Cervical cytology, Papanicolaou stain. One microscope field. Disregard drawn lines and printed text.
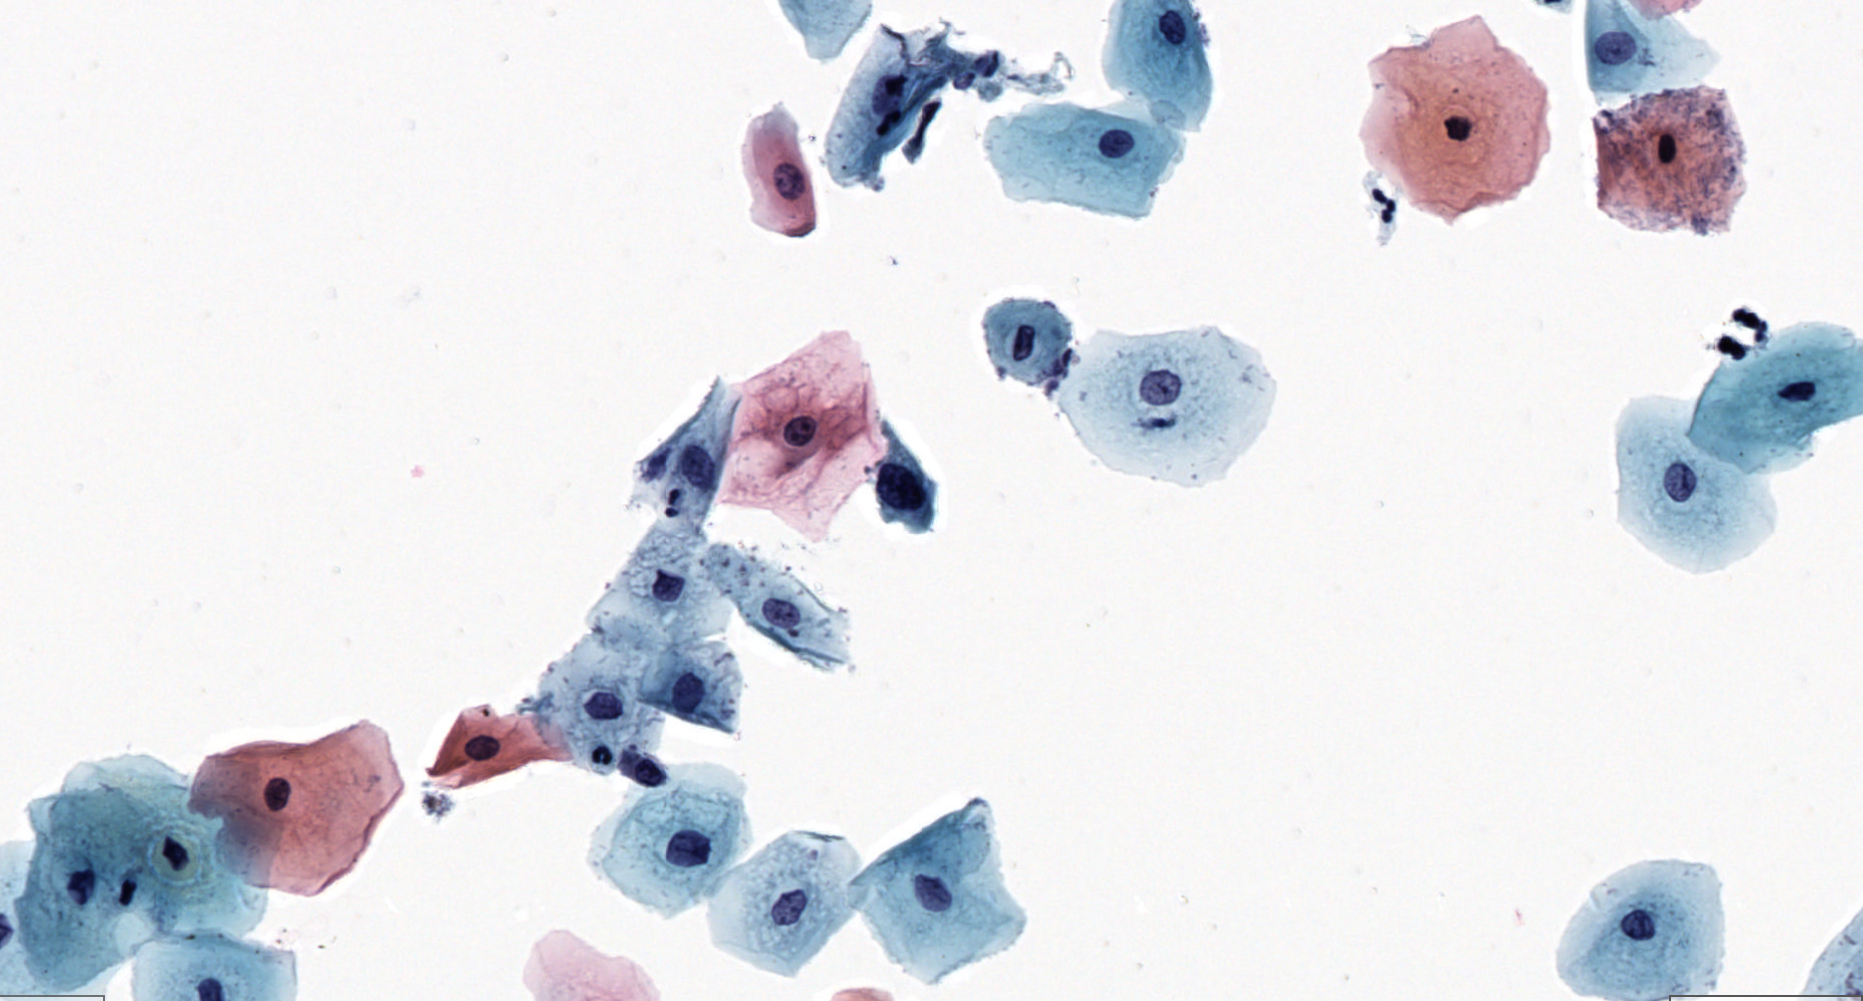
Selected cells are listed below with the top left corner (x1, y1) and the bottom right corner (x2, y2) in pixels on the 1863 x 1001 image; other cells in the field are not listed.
Superficial squamous cell(s) at x1=187, y1=668, x2=435, y2=917
Superficial squamous cell(s) at x1=692, y1=291, x2=890, y2=546
HSIL at x1=853, y1=398, x2=987, y2=559
Superficial squamous cell(s) at x1=1327, y1=0, x2=1566, y2=231
Superficial squamous cell(s) at x1=1585, y1=68, x2=1781, y2=242